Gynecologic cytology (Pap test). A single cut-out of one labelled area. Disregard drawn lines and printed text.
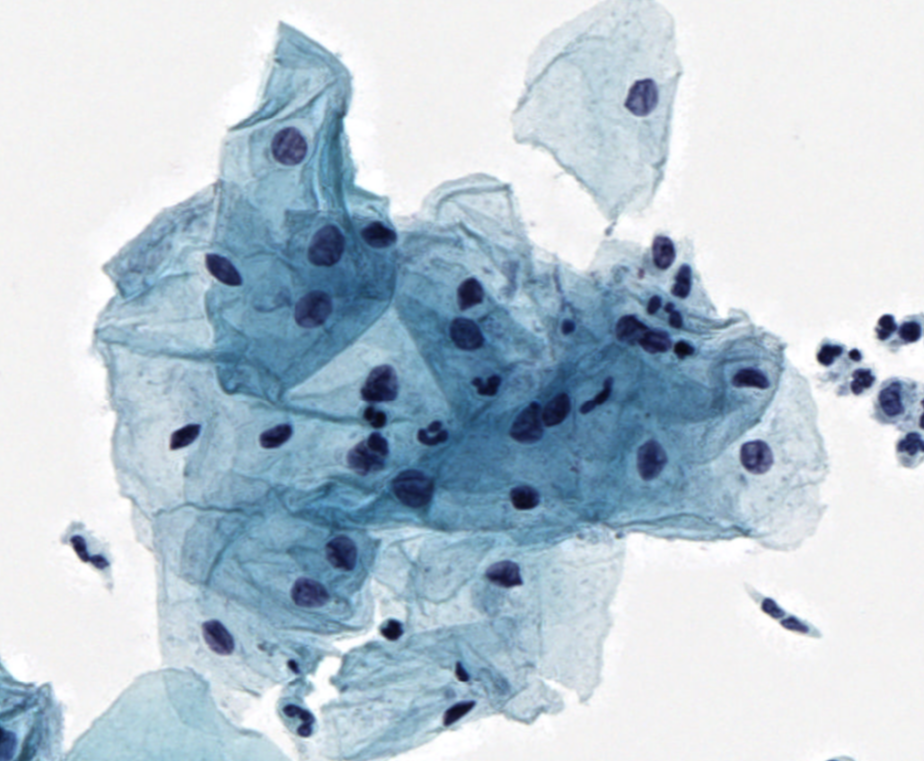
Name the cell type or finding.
Interpretation: intermediate squamous cell(s).